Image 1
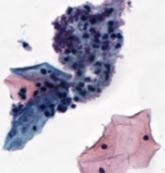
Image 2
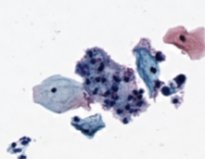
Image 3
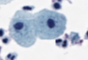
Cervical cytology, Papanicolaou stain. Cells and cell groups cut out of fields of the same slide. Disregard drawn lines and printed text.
Image 1: shift in flora suggestive of bacterial vaginosis
Image 2: shift in flora suggestive of bacterial vaginosis
Image 3: squamous metaplasia